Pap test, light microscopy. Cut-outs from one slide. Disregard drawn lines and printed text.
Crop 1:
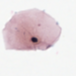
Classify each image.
The finding here is superficial squamous cell(s).
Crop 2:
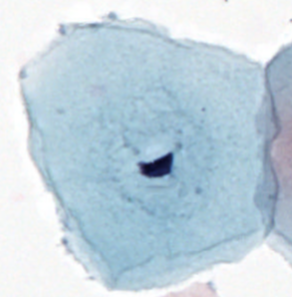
Seen here: intermediate squamous cell(s) (category: normal cellular component).
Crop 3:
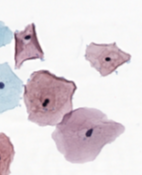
Read as superficial squamous cell(s).
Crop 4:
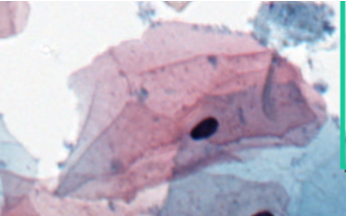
Read as superficial squamous cell(s).
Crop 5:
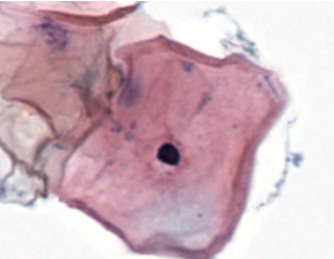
Seen here: superficial squamous cell(s) (category: normal cellular component).
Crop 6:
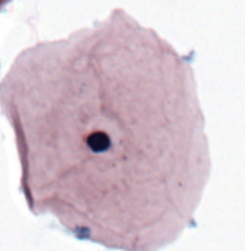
Seen here: superficial squamous cell(s) (category: normal cellular component).
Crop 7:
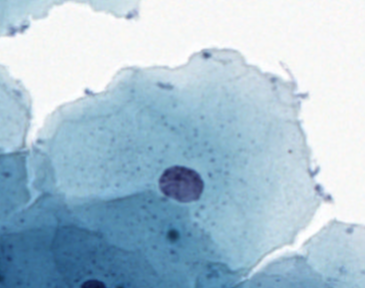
Intermediate squamous cell(s).
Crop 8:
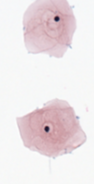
Superficial squamous cell(s). Category: normal cellular component.